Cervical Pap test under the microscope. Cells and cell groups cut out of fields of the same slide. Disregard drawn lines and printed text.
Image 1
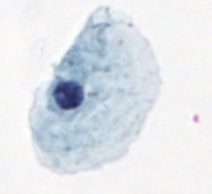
The finding here is intermediate squamous cell(s).
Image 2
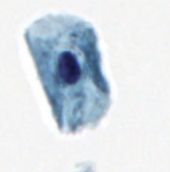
Read as intermediate squamous cell(s).